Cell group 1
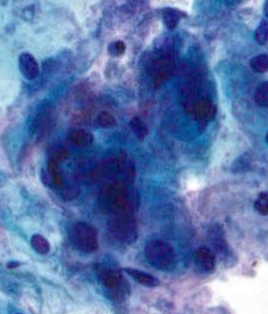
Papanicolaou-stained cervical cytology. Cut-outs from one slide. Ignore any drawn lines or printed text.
{"finding": "endocervical cell(s)", "category": "normal cellular component"}
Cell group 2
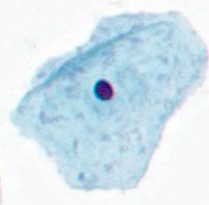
{"finding": "superficial squamous cell(s)", "category": "normal cellular component"}
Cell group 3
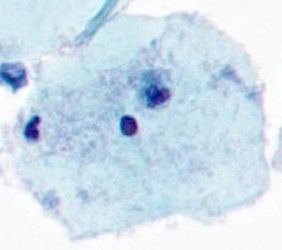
{"finding": "superficial squamous cell(s)", "category": "normal cellular component"}